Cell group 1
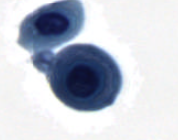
Cervical Pap test under the microscope.
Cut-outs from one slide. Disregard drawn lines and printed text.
Interpretation: parabasal cell(s).
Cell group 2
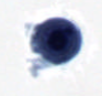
Basal cell(s). Category: normal cellular component.
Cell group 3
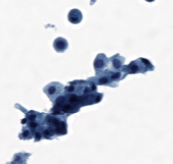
Seen here: parabasal cell(s) (category: normal cellular component).
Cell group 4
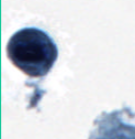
Seen here: basal cell(s) (category: normal cellular component).
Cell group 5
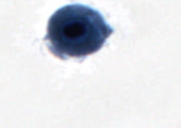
Parabasal cell(s). Category: normal cellular component.
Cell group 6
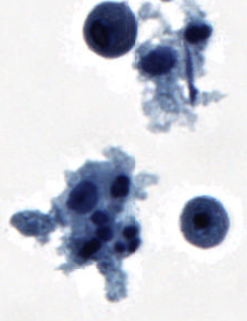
Basal cell(s). Category: normal cellular component.
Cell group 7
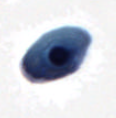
Basal cell(s).
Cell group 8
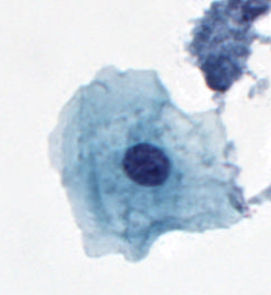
Interpretation: intermediate squamous cell(s).